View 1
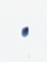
Cervical cytology, Papanicolaou stain.
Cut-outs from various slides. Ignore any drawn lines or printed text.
Seen here: Trichomonas vaginalis (category: organism).
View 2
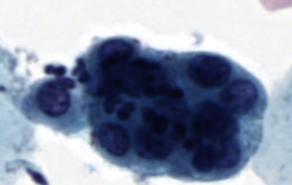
Read as atypical squamous cells of undetermined significance (ASC-US).
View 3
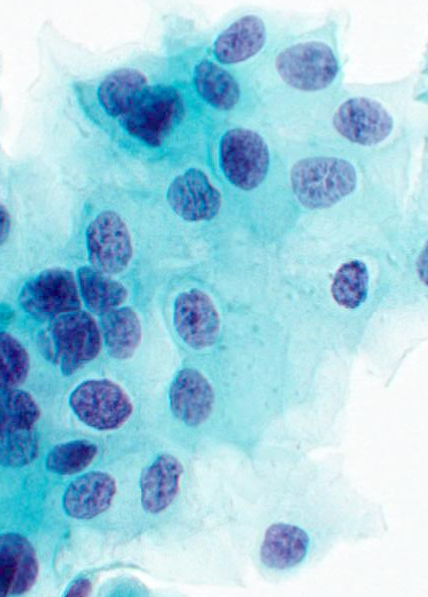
LSIL.
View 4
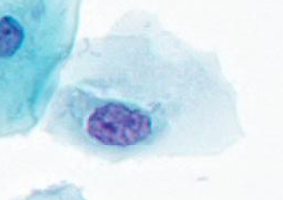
Interpretation: HSV-infected cell(s).
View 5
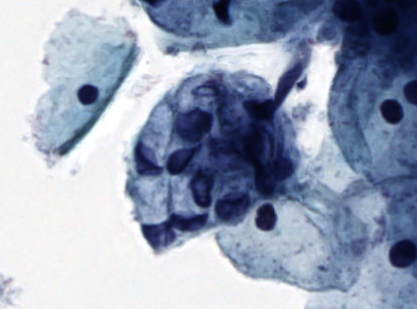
Read as endocervical glandular cell(s).
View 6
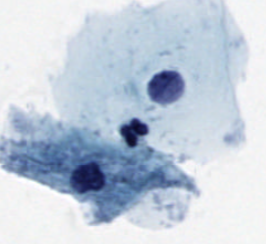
Read as intermediate squamous cell(s).
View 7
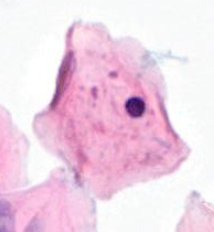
The finding here is superficial squamous cell(s).
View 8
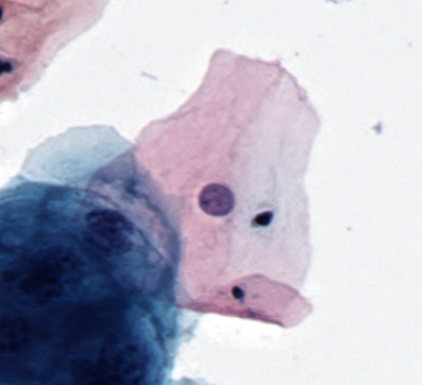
Seen here: intermediate squamous cell(s) (category: normal cellular component).